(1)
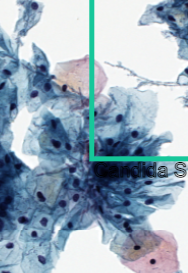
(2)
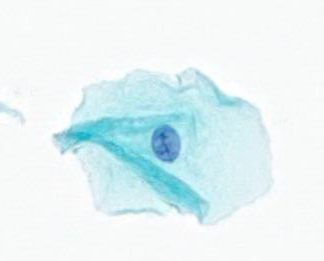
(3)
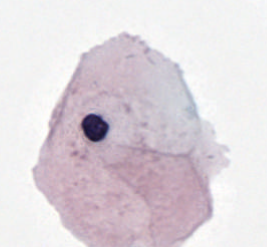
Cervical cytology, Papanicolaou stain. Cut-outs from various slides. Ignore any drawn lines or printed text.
Image 1: Candida spp.
Image 2: intermediate squamous cell(s)
Image 3: superficial squamous cell(s)